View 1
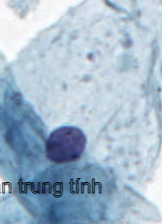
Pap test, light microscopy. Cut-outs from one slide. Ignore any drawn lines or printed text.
Seen here: intermediate squamous cell(s) (category: normal cellular component).
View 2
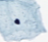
Superficial squamous cell(s). Category: normal cellular component.
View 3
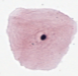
The finding here is superficial squamous cell(s).